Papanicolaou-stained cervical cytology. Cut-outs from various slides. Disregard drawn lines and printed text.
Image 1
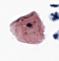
Interpretation: superficial squamous cell(s).
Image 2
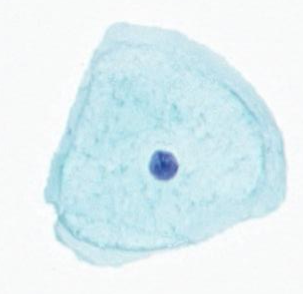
Intermediate squamous cell(s).
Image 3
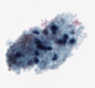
This shows neutrophil(s).
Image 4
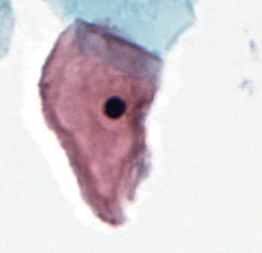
Interpretation: superficial squamous cell(s).
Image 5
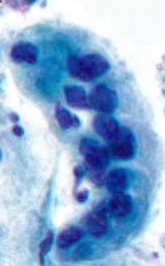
Endocervical cell(s).
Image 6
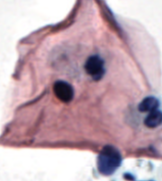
The finding here is superficial squamous cell(s).
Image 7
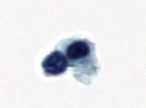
Interpretation: neutrophil(s).
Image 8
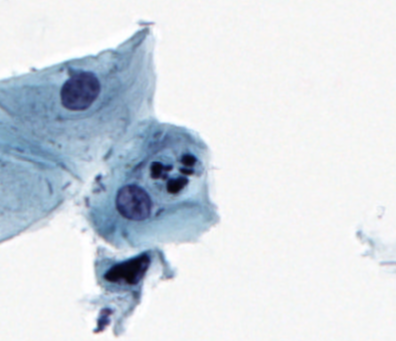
Seen here: intermediate squamous cell(s) (category: normal cellular component).